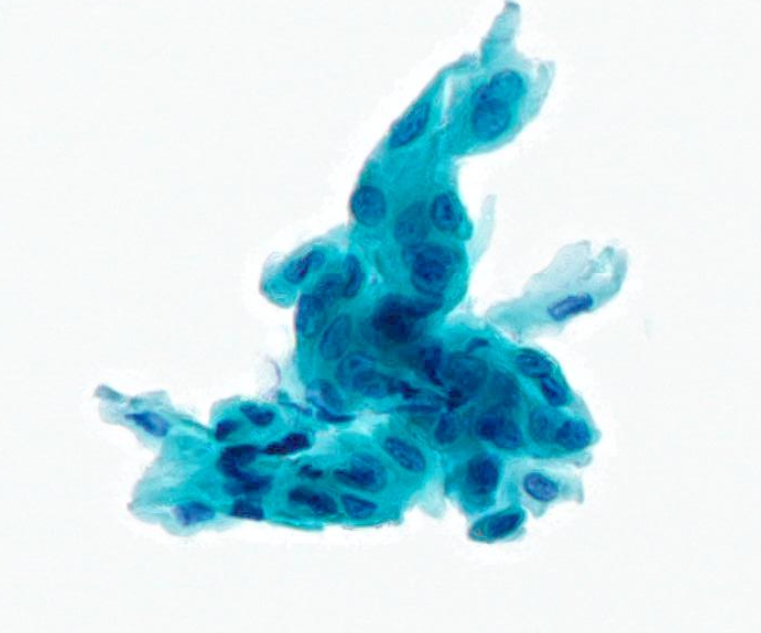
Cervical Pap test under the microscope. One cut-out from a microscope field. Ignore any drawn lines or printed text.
Interpretation: squamous metaplasia.